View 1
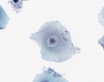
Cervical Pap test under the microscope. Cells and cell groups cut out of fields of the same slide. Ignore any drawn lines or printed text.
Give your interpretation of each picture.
Interpretation: squamous cell(s) with a perinuclear halo.
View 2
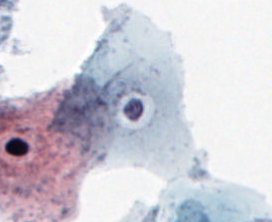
Interpretation: squamous cell(s) with a perinuclear halo.
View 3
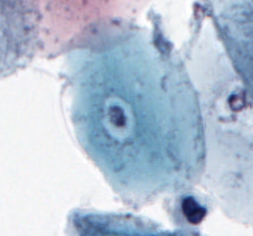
Interpretation: squamous cell(s) with a perinuclear halo.
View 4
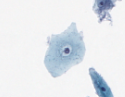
Interpretation: squamous cell(s) with a perinuclear halo.
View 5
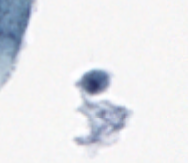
Interpretation: Trichomonas vaginalis.